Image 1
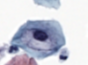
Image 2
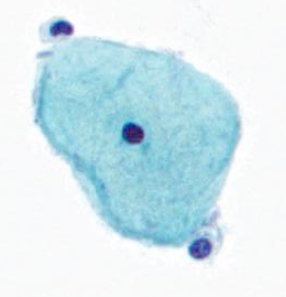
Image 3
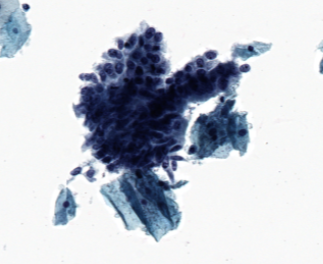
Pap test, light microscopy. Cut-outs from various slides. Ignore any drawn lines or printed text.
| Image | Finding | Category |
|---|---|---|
| 1 | ASC-US | epithelial cell abnormality, squamous |
| 2 | superficial squamous cell(s) | normal cellular component |
| 3 | atypical endocervical cells, favor neoplastic | epithelial cell abnormality, glandular |